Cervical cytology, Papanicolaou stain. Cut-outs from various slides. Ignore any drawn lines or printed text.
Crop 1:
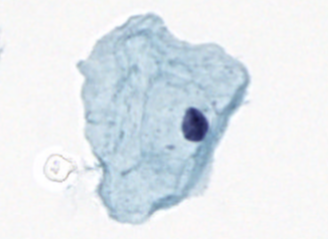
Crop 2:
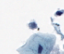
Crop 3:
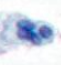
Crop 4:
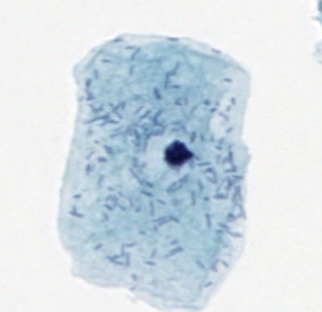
{"crop_1": "intermediate squamous cell(s)", "crop_2": "Trichomonas vaginalis", "crop_3": "neutrophil(s)", "crop_4": "intermediate squamous cell(s)"}